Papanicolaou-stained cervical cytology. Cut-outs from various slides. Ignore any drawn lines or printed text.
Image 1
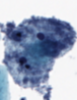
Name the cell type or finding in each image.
Interpretation: shift in flora suggestive of bacterial vaginosis.
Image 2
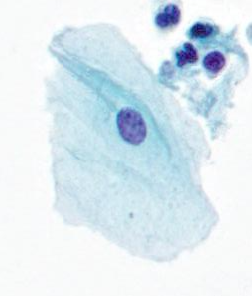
Intermediate squamous cell(s).
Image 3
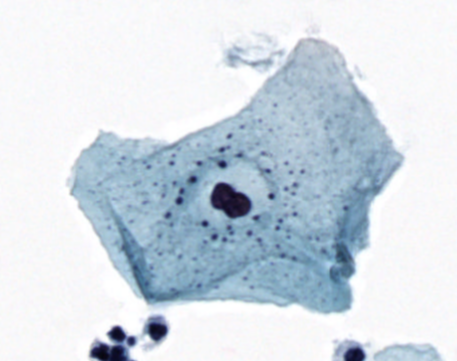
ASC-US.
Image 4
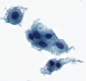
Interpretation: parabasal cell(s).
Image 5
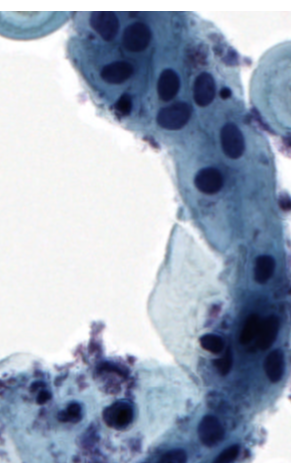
Seen here: atypical squamous cells, cannot exclude HSIL (ASC-H) (category: epithelial cell abnormality, squamous).
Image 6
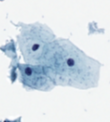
Intermediate squamous cell(s).
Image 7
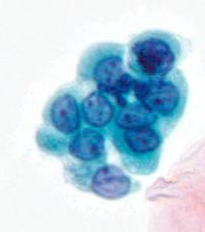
Interpretation: HSIL.
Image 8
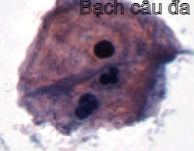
Interpretation: superficial squamous cell(s).